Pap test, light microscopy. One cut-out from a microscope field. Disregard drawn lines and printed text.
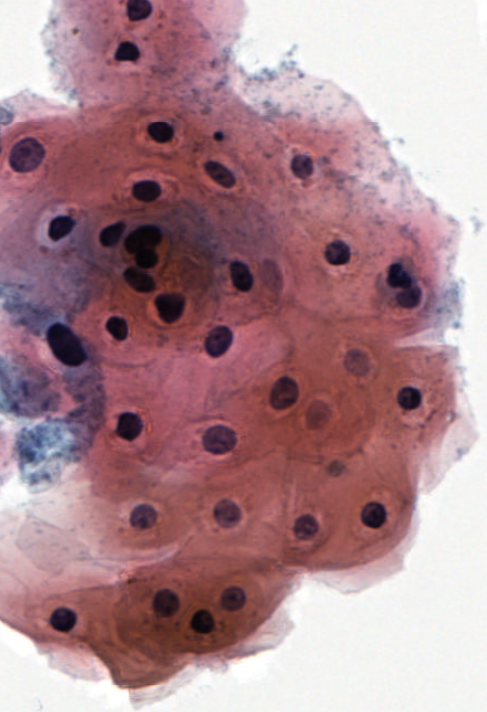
This shows keratotic change.